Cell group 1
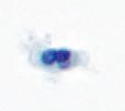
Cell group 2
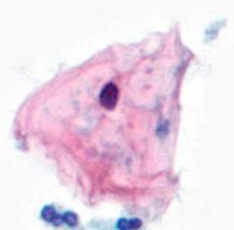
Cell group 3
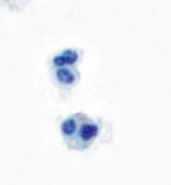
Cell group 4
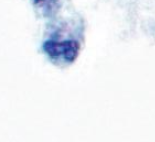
Cervical Pap test under the microscope.
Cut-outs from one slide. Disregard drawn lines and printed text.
Cell group 1: neutrophil(s)
Cell group 2: superficial squamous cell(s)
Cell group 3: neutrophil(s)
Cell group 4: neutrophil(s)